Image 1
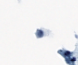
Gynecologic cytology (Pap test).
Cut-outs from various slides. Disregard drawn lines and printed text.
Interpretation: Trichomonas vaginalis.
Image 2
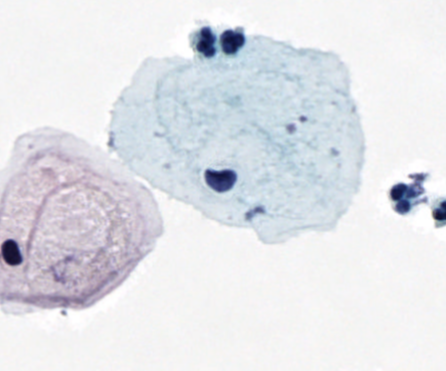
The finding here is superficial squamous cell(s).
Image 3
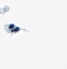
Interpretation: neutrophil(s).